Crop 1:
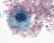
Gynecologic cytology (Pap test).
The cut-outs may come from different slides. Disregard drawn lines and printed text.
The finding here is squamous metaplasia.
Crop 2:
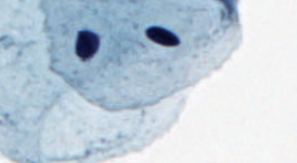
Seen here: superficial squamous cell(s) (category: normal cellular component).
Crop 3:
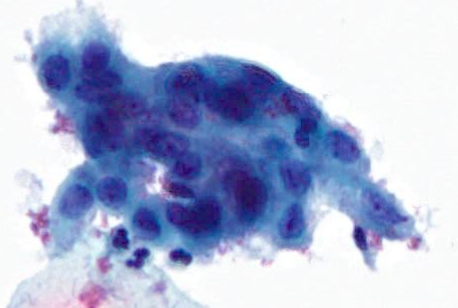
Seen here: squamous metaplasia (category: non-neoplastic finding).
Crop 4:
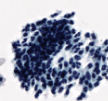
This shows neutrophil(s).
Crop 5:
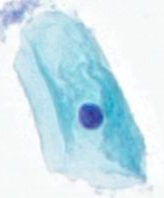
Intermediate squamous cell(s). Category: normal cellular component.